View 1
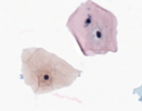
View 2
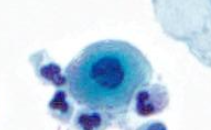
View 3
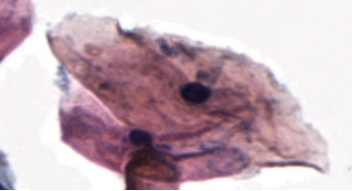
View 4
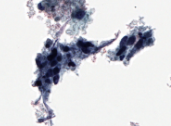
Cervical cytology, Papanicolaou stain.
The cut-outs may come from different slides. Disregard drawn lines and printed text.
View 1: superficial squamous cell(s)
View 2: squamous metaplasia
View 3: superficial squamous cell(s)
View 4: HSIL